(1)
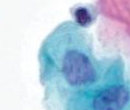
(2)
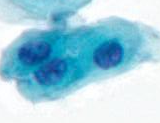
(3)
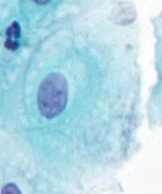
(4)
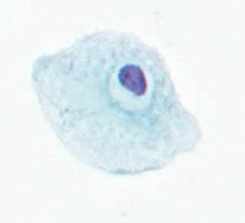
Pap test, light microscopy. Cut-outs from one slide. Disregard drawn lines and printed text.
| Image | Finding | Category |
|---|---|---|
| 1 | squamous metaplasia | non-neoplastic finding |
| 2 | squamous metaplasia | non-neoplastic finding |
| 3 | intermediate squamous cell(s) | normal cellular component |
| 4 | intermediate squamous cell(s) | normal cellular component |